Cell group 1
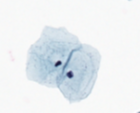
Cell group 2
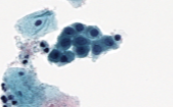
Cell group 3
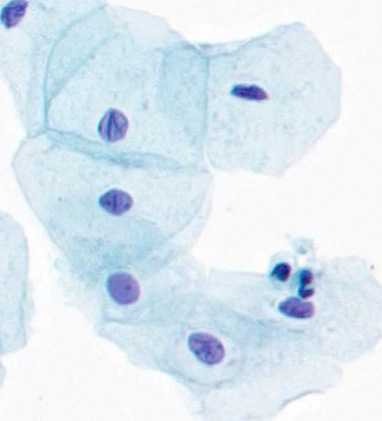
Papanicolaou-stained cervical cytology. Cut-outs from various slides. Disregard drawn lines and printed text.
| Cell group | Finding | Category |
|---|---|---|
| 1 | superficial squamous cell(s) | normal cellular component |
| 2 | squamous metaplasia | non-neoplastic finding |
| 3 | intermediate squamous cell(s) | normal cellular component |